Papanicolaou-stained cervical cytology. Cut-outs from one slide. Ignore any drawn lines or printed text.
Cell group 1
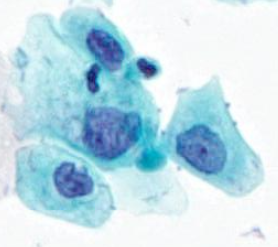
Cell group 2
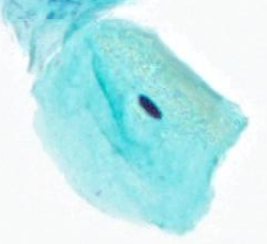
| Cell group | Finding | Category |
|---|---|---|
| 1 | low-grade squamous intraepithelial lesion (LSIL) | epithelial cell abnormality, squamous |
| 2 | superficial squamous cell(s) | normal cellular component |